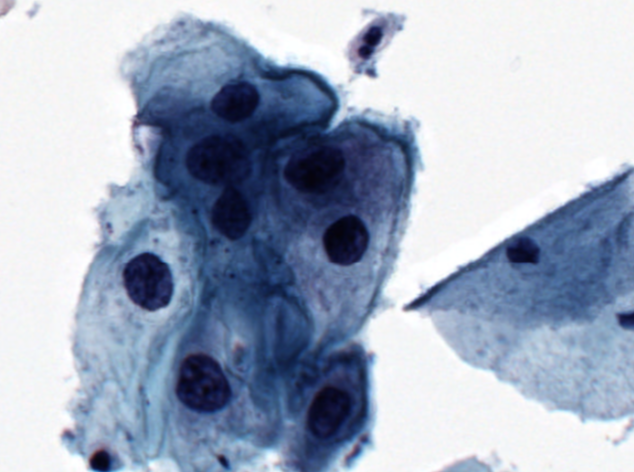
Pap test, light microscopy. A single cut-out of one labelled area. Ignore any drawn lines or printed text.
Interpretation: atypical squamous cells of undetermined significance (ASC-US).